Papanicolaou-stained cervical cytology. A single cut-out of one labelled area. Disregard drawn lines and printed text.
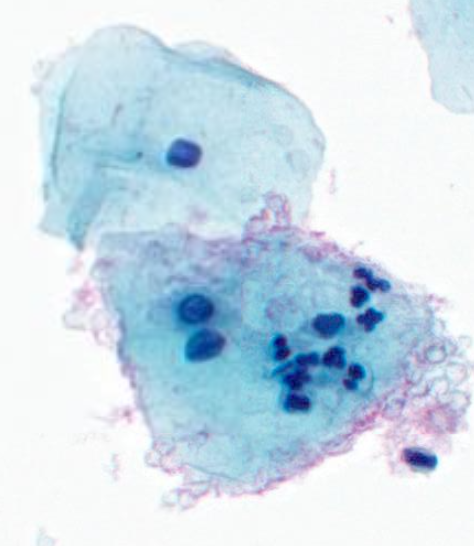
Intermediate squamous cell(s). Category: normal cellular component.